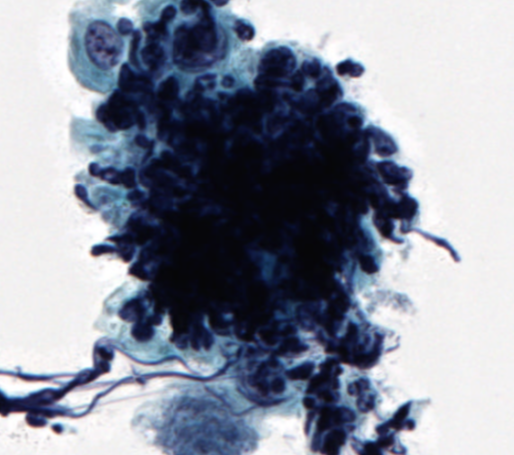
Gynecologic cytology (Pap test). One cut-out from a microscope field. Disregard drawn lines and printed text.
Finding: intermediate squamous cell(s)
Category: normal cellular component